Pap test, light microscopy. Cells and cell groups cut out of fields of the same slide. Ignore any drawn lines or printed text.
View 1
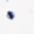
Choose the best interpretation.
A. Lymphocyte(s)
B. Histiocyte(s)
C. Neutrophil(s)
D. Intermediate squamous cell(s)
C. Neutrophil(s)
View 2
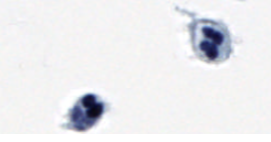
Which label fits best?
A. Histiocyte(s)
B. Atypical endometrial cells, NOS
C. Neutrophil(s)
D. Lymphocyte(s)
C. Neutrophil(s)
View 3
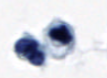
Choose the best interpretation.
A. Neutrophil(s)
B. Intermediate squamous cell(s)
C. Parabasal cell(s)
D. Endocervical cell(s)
A. Neutrophil(s)